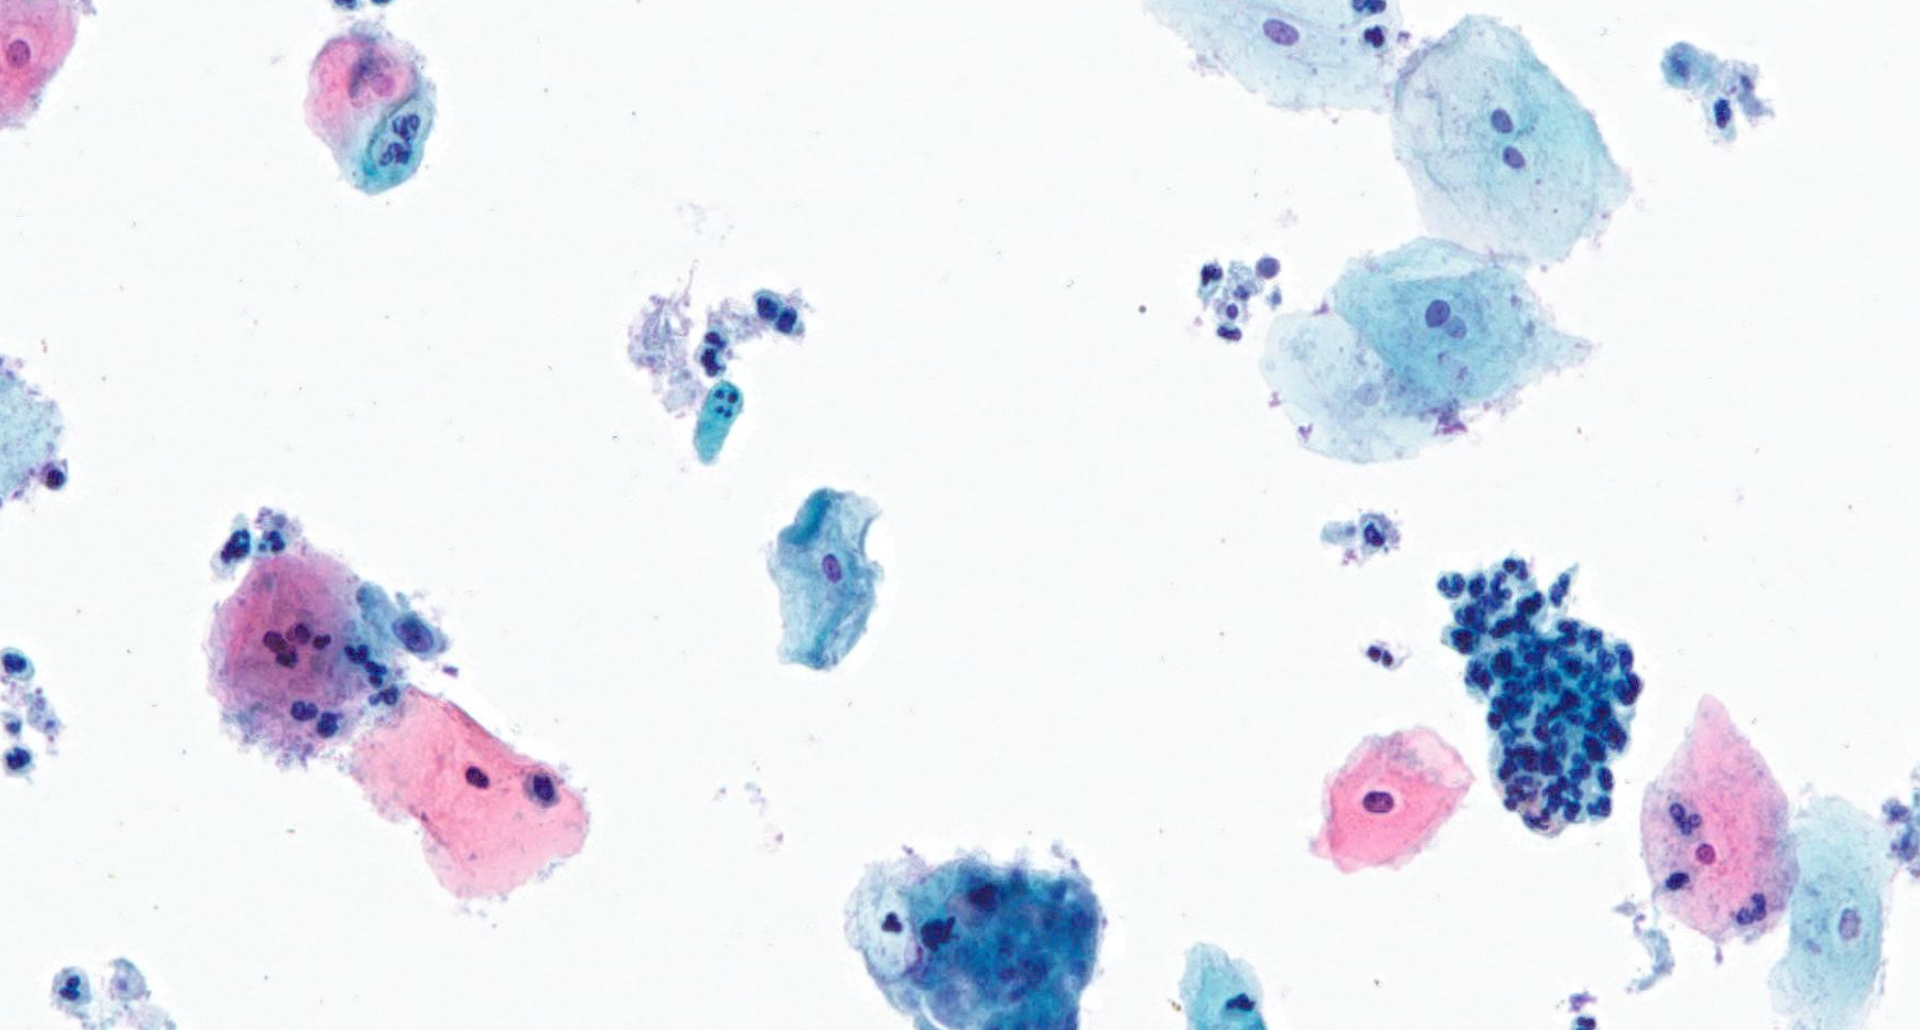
Cervical Pap test under the microscope.
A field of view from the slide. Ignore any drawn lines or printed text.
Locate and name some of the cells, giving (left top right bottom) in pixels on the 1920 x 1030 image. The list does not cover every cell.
- (330 661 603 933): superficial squamous cell(s)
- (1305 716 1484 889): atypical squamous cells of undetermined significance (ASC-US)